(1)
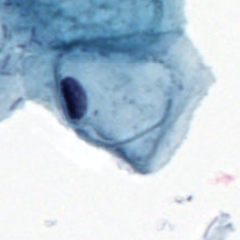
Papanicolaou-stained cervical cytology.
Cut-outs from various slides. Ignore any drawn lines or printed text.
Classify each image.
Intermediate squamous cell(s).
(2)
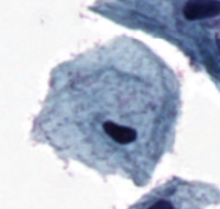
Superficial squamous cell(s).
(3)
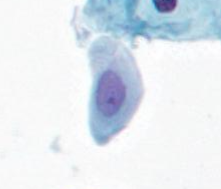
Squamous metaplasia. Category: non-neoplastic finding.
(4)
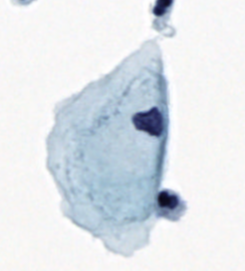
Read as intermediate squamous cell(s).
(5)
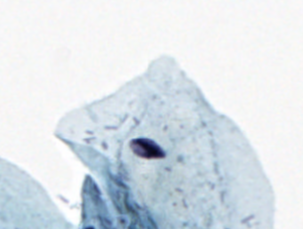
This shows superficial squamous cell(s).